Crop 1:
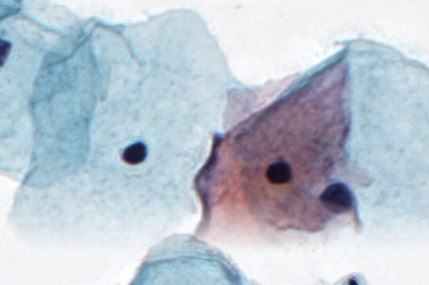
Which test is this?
Cervical Pap test under the microscope.
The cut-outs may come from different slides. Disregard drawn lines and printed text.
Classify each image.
This shows superficial squamous cell(s).
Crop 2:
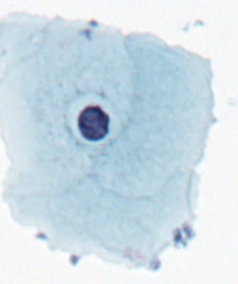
The finding here is intermediate squamous cell(s).
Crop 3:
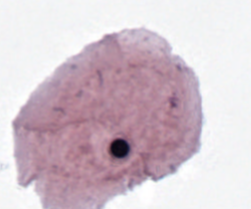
Superficial squamous cell(s). Category: normal cellular component.
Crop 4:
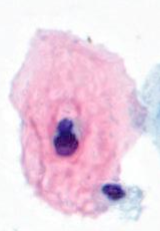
Superficial squamous cell(s). Category: normal cellular component.
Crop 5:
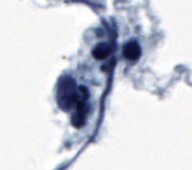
Read as Gardnerella vaginalis.